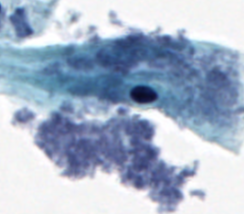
Pap test, light microscopy.
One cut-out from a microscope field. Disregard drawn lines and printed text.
Seen here: Gardnerella vaginalis (shift in flora suggestive of bacterial vaginosis) (category: organism).